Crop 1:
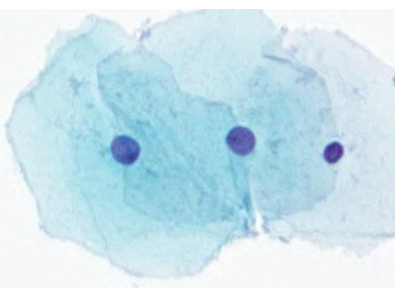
Cervical Pap test under the microscope.
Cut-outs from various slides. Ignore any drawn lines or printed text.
Intermediate squamous cell(s).
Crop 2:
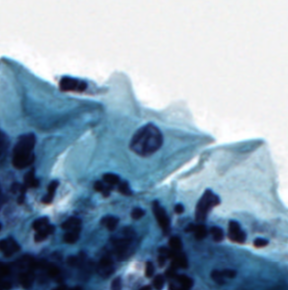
This shows intermediate squamous cell(s).
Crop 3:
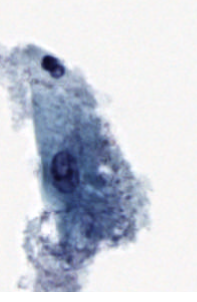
Read as intermediate squamous cell(s).
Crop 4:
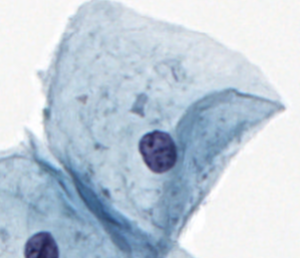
Seen here: intermediate squamous cell(s) (category: normal cellular component).
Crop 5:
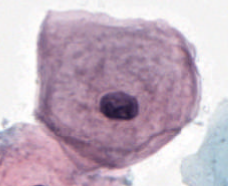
Intermediate squamous cell(s).